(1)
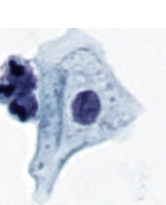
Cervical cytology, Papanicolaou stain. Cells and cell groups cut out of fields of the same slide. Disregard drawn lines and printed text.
Seen here: intermediate squamous cell(s) (category: normal cellular component).
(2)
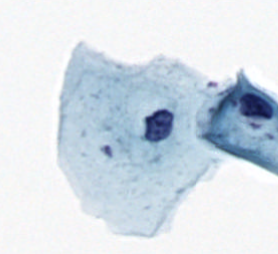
The finding here is intermediate squamous cell(s).